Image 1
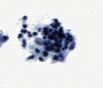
Pap test, light microscopy.
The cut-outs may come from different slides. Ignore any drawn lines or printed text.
Read as polymorphonuclear neutrophil(s).
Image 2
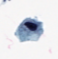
The finding here is atypical squamous cells, cannot exclude HSIL (ASC-H).
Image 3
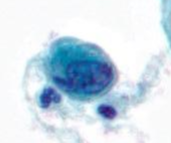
HSIL. Category: epithelial cell abnormality, squamous.
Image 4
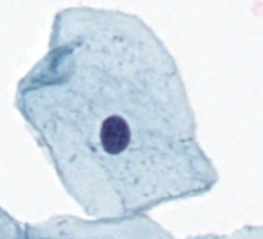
The finding here is intermediate squamous cell(s).
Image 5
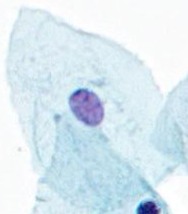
Intermediate squamous cell(s).
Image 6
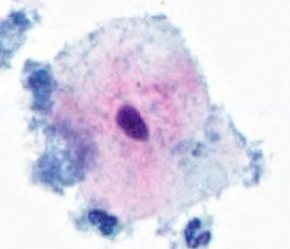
Seen here: Gardnerella vaginalis (category: organism).